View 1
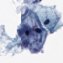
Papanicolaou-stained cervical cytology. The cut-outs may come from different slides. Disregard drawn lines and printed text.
Finding: Gardnerella vaginalis
Category: organism
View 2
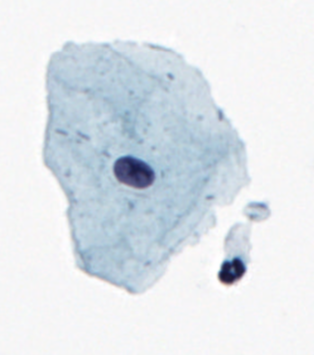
Finding: intermediate squamous cell(s)
Category: normal cellular component
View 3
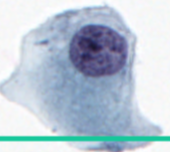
Finding: atypical squamous cells of undetermined significance (ASC-US)
Category: epithelial cell abnormality, squamous
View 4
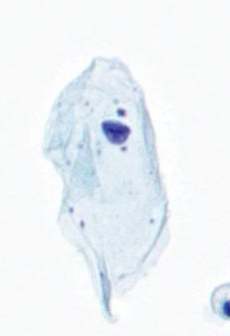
Finding: intermediate squamous cell(s)
Category: normal cellular component
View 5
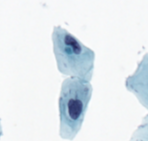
Finding: low-grade squamous intraepithelial lesion (LSIL)
Category: epithelial cell abnormality, squamous
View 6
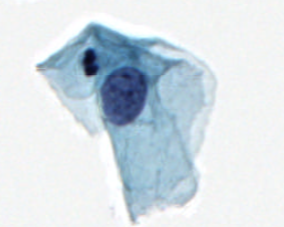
Finding: atypical squamous cells of undetermined significance (ASC-US)
Category: epithelial cell abnormality, squamous
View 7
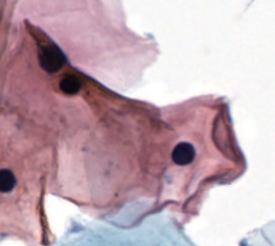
Finding: superficial squamous cell(s)
Category: normal cellular component
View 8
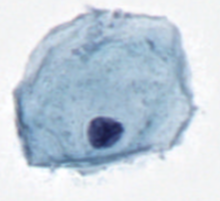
Finding: intermediate squamous cell(s)
Category: normal cellular component